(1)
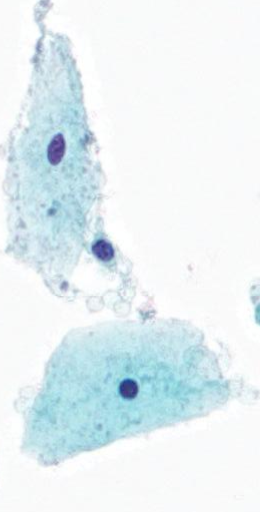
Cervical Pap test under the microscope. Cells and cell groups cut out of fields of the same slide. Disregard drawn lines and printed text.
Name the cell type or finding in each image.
Read as intermediate squamous cell(s).
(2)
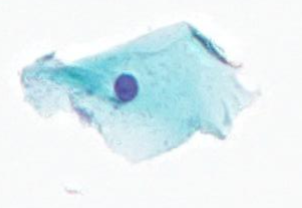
Interpretation: intermediate squamous cell(s).
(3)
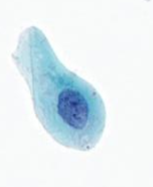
Squamous metaplasia.
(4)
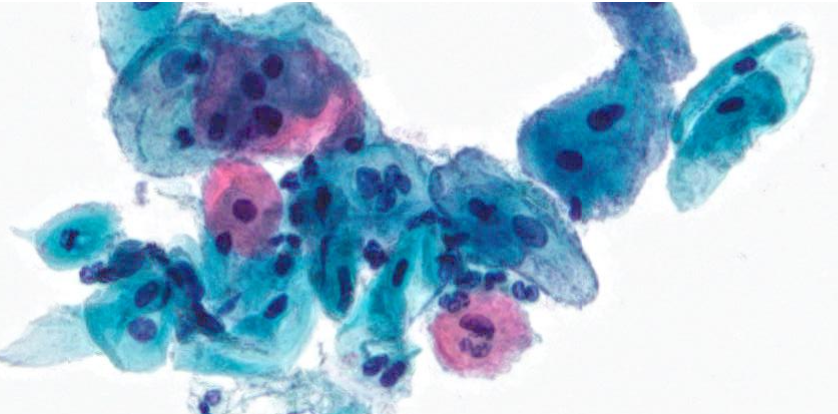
The finding here is intermediate squamous cell(s).
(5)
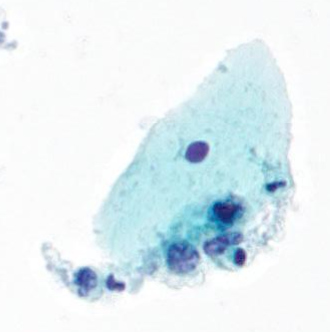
Read as superficial squamous cell(s).